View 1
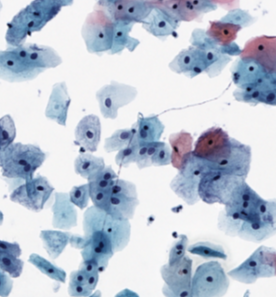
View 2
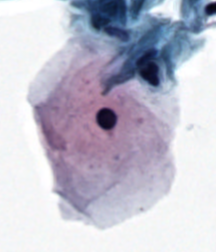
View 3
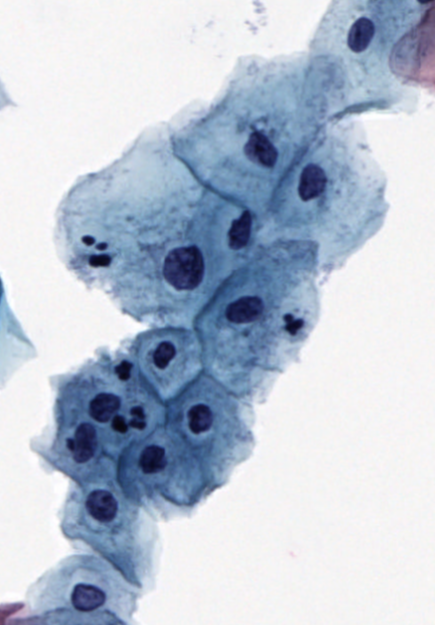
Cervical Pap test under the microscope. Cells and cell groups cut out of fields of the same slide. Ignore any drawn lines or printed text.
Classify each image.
View 1: fungal organisms morphologically consistent with Candida spp.
View 2: superficial squamous cell(s)
View 3: intermediate squamous cell(s)